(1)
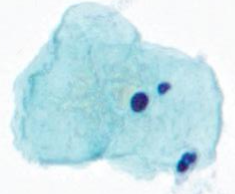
Pap test, light microscopy.
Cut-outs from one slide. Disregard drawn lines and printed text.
Superficial squamous cell(s). Category: normal cellular component.
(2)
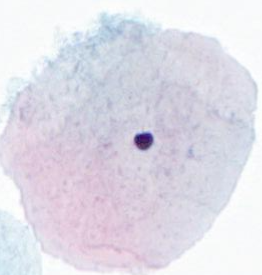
Superficial squamous cell(s).
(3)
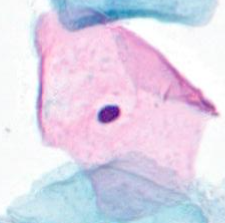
Interpretation: superficial squamous cell(s).
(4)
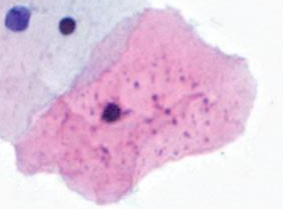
Superficial squamous cell(s).